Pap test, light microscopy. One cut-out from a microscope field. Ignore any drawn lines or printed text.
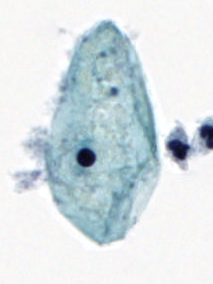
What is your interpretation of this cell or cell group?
This shows superficial squamous cell(s).